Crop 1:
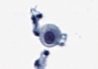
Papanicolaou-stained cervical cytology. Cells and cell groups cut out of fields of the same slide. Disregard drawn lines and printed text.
{"finding": "parabasal cell(s)", "category": "normal cellular component"}
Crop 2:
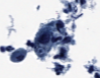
{"finding": "Gardnerella vaginalis", "category": "organism"}
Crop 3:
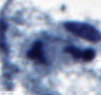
{"finding": "neutrophil(s)"}
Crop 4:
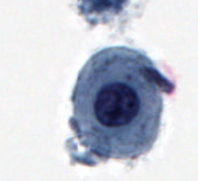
{"finding": "squamous metaplasia", "category": "non-neoplastic finding"}
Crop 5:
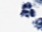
{"finding": "neutrophil(s)"}
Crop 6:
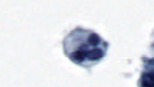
{"finding": "neutrophil(s)"}
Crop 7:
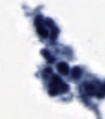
{"finding": "neutrophil(s)"}
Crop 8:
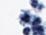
{"finding": "neutrophil(s)"}